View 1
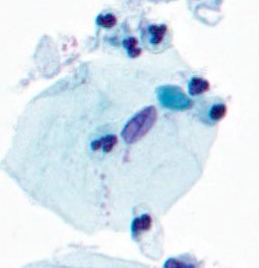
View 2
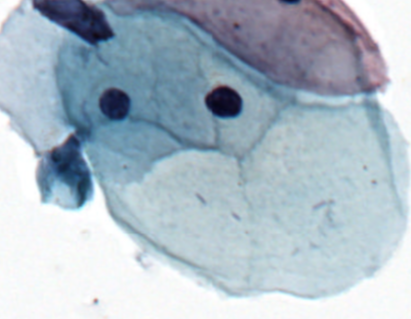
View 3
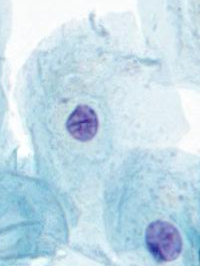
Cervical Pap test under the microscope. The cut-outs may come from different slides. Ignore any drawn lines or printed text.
View 1: intermediate squamous cell(s)
View 2: intermediate squamous cell(s)
View 3: intermediate squamous cell(s)